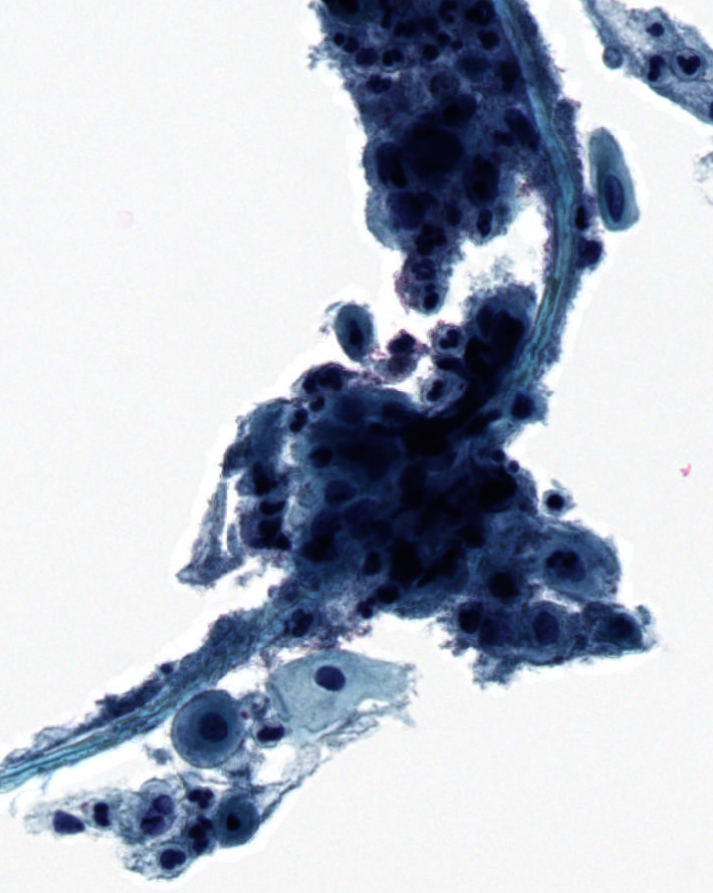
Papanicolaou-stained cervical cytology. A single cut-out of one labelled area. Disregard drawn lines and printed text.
Interpretation: parabasal cell(s).